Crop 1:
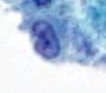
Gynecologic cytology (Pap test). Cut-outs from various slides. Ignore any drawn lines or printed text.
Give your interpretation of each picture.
Histiocyte(s).
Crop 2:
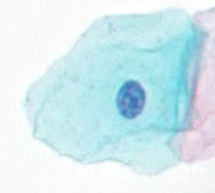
The finding here is intermediate squamous cell(s).
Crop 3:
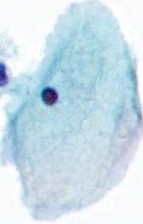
Read as superficial squamous cell(s).
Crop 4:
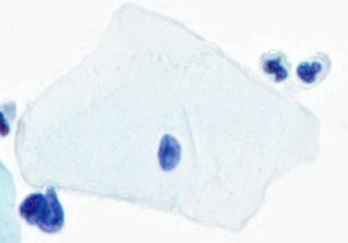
Read as superficial squamous cell(s).
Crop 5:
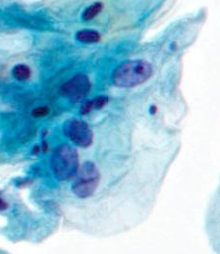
Read as ASC-US.
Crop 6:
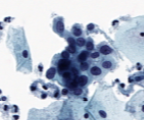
Read as atypical squamous cells, cannot exclude HSIL (ASC-H).